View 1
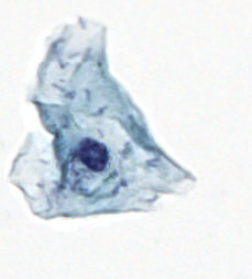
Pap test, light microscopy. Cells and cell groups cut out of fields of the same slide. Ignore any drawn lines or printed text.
{"finding": "ASC-US", "category": "epithelial cell abnormality, squamous"}
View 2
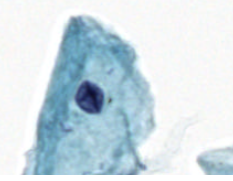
{"finding": "intermediate squamous cell(s)", "category": "normal cellular component"}
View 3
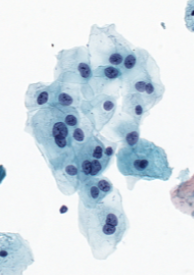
{"finding": "LSIL", "category": "epithelial cell abnormality, squamous"}
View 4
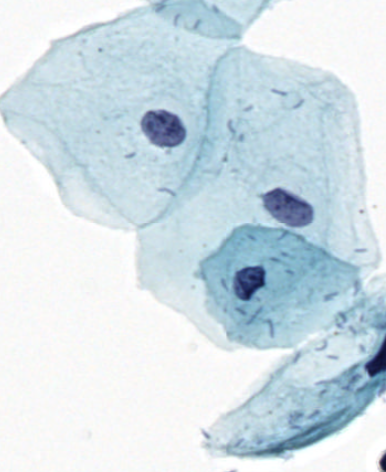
{"finding": "intermediate squamous cell(s)", "category": "normal cellular component"}